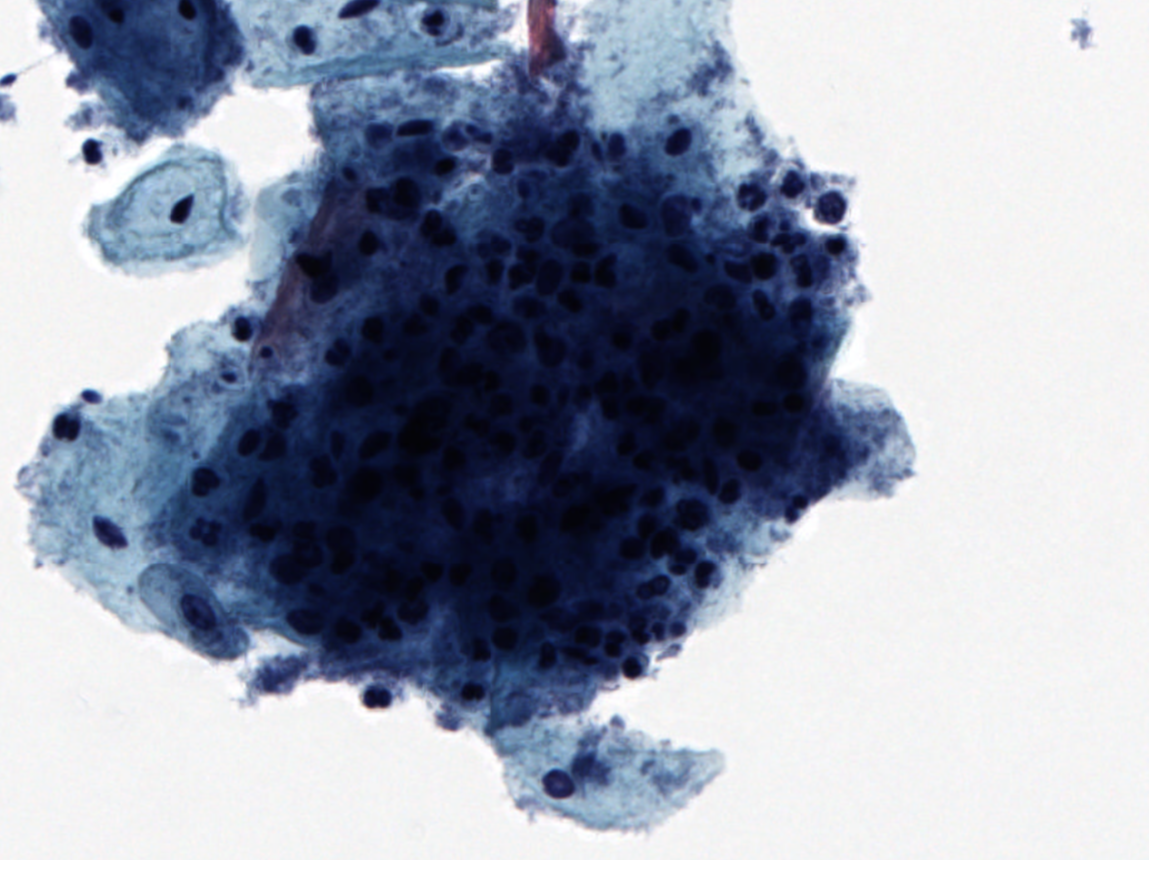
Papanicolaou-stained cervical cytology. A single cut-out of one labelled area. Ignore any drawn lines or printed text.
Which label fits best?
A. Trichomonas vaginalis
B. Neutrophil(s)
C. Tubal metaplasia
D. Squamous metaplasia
B. Neutrophil(s)